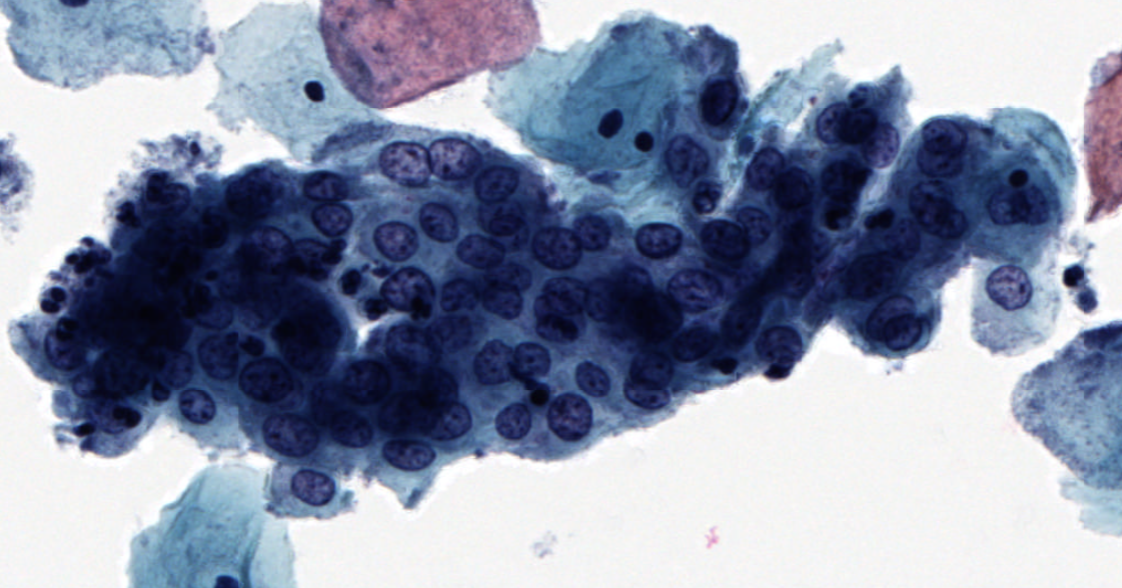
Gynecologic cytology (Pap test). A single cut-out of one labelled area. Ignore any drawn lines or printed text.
Endocervical cell(s). Category: normal cellular component.